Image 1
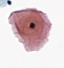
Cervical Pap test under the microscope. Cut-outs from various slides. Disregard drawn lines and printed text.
{"finding": "superficial squamous cell(s)", "category": "normal cellular component"}
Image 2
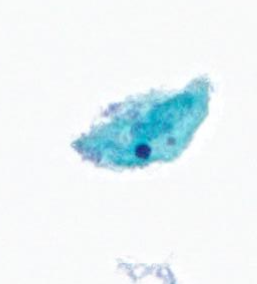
{"finding": "superficial squamous cell(s)", "category": "normal cellular component"}
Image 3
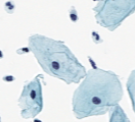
{"finding": "intermediate squamous cell(s)", "category": "normal cellular component"}
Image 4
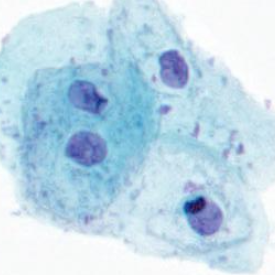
{"finding": "Gardnerella vaginalis", "category": "organism"}
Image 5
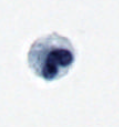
{"finding": "neutrophil(s)"}
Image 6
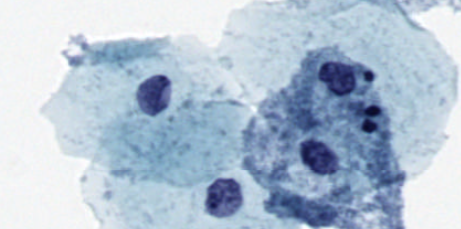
{"finding": "Gardnerella vaginalis", "category": "organism"}
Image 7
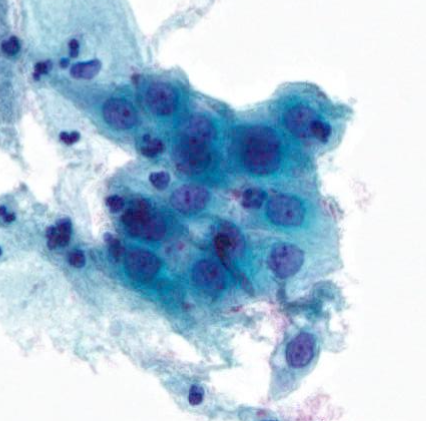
{"finding": "squamous metaplasia", "category": "non-neoplastic finding"}
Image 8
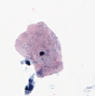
{"finding": "superficial squamous cell(s)", "category": "normal cellular component"}